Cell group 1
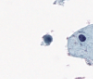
Gynecologic cytology (Pap test).
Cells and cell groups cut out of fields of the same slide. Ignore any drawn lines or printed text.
This shows Trichomonas vaginalis.
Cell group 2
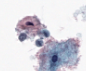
The finding here is Trichomonas vaginalis.
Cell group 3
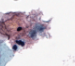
Interpretation: Trichomonas vaginalis.
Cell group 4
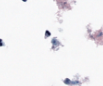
Trichomonas vaginalis.
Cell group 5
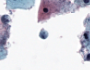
Interpretation: Trichomonas vaginalis.